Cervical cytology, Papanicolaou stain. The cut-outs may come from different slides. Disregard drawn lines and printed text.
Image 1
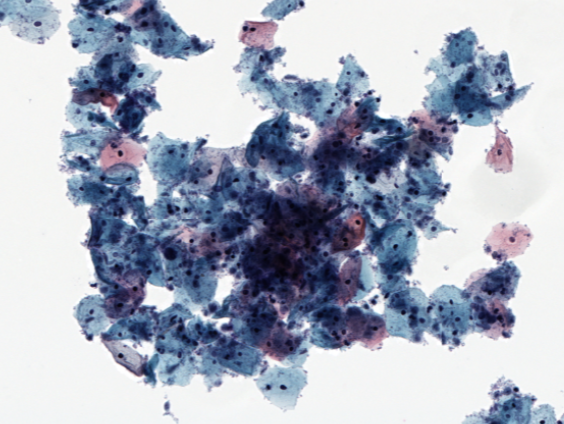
Finding: Gardnerella vaginalis
Category: organism
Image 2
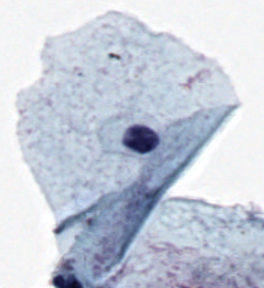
Finding: intermediate squamous cell(s)
Category: normal cellular component
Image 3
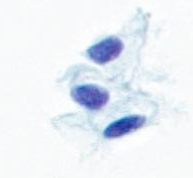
Finding: endocervical glandular cell(s)
Category: normal cellular component